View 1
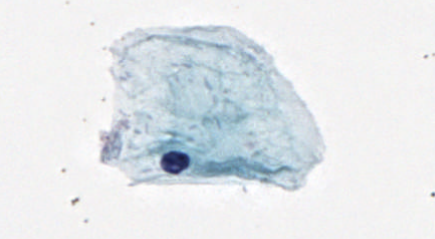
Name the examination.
Pap test, light microscopy.
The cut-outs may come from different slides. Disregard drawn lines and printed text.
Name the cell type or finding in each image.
Interpretation: polymorphonuclear neutrophil(s).
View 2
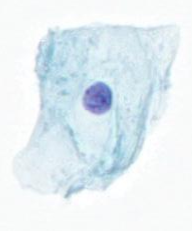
This shows intermediate squamous cell(s).
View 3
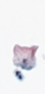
Superficial squamous cell(s).
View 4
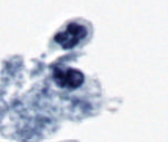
Interpretation: polymorphonuclear neutrophil(s).